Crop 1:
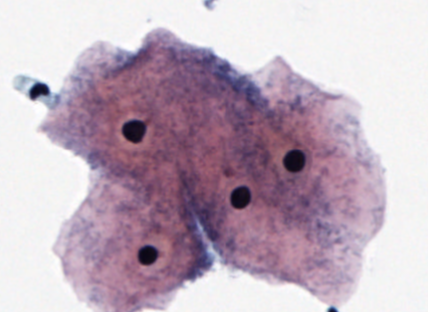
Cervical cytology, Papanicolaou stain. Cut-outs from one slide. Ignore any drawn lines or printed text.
Interpretation: superficial squamous cell(s).
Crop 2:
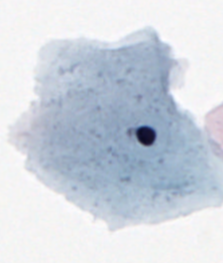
The finding here is superficial squamous cell(s).
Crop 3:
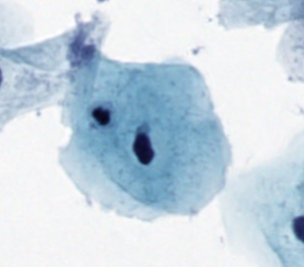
The finding here is superficial squamous cell(s).
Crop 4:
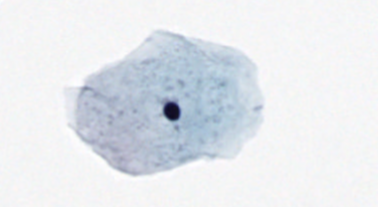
Superficial squamous cell(s).
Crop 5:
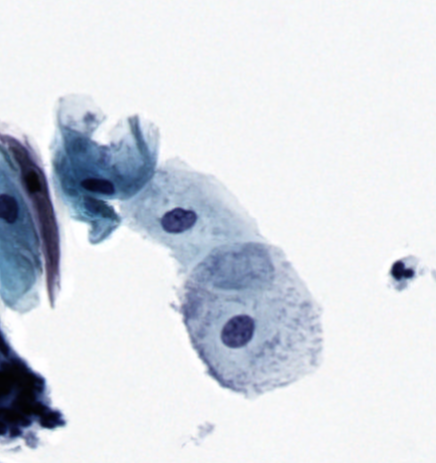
Read as superficial squamous cell(s).